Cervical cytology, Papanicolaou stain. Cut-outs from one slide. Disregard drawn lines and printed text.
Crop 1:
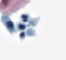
Seen here: Trichomonas vaginalis (category: organism).
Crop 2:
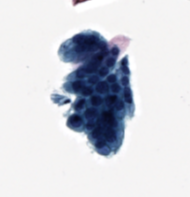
Seen here: endocervical glandular cell(s) (category: normal cellular component).